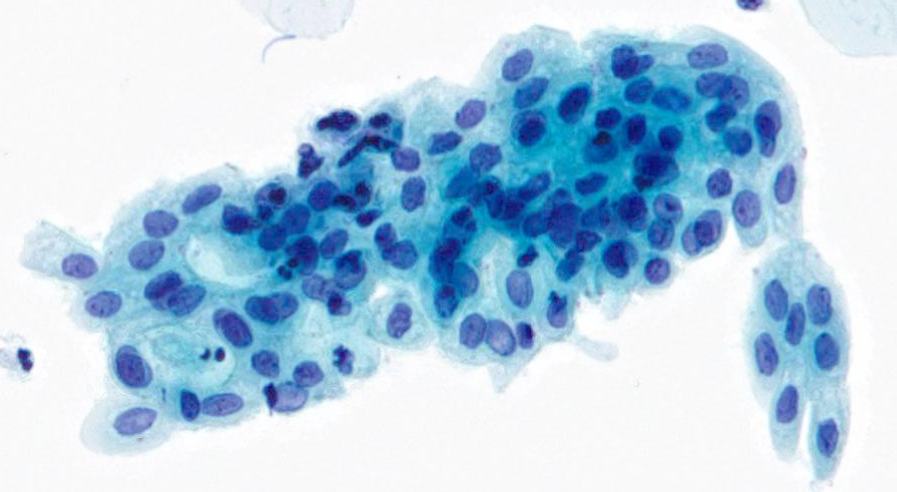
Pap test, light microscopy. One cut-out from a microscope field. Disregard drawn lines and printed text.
Squamous metaplasia. Category: non-neoplastic finding.